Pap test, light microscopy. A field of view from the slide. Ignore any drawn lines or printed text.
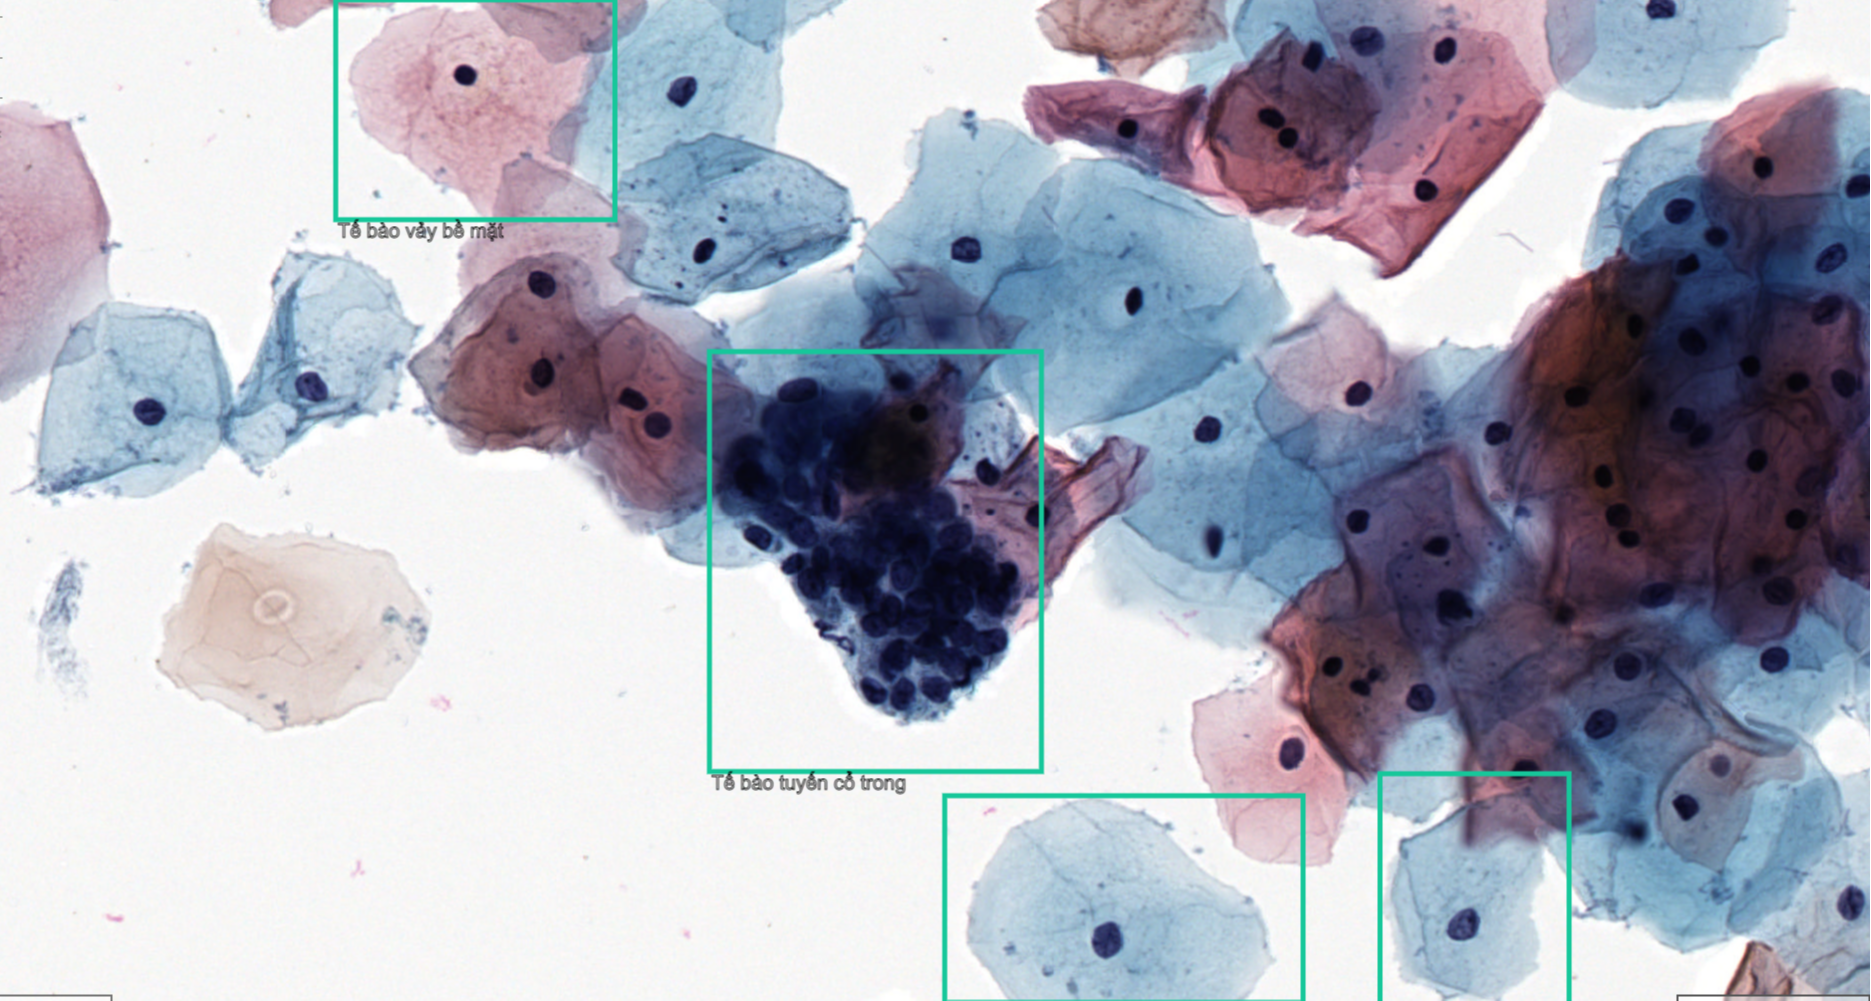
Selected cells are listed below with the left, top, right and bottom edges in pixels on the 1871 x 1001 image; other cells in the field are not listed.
1. Intermediate squamous cell(s): left=35, top=293, right=239, bottom=508
2. Superficial squamous cell(s): left=171, top=524, right=444, bottom=741
3. Superficial squamous cell(s): left=336, top=0, right=615, bottom=220
4. Endocervical glandular cell(s): left=710, top=352, right=1042, bottom=772
5. Intermediate squamous cell(s): left=1381, top=774, right=1570, bottom=1001